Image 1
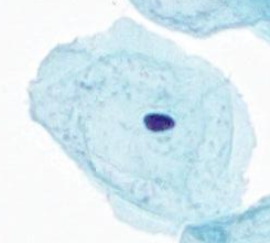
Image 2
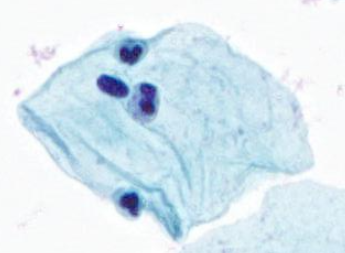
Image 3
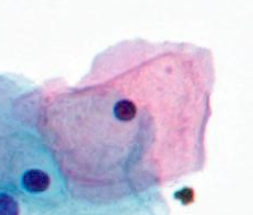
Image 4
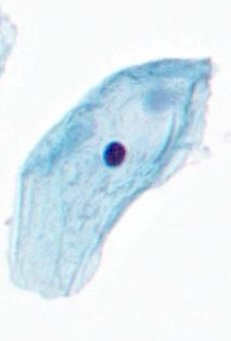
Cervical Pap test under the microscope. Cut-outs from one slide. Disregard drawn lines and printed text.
Image 1: superficial squamous cell(s)
Image 2: superficial squamous cell(s)
Image 3: superficial squamous cell(s)
Image 4: superficial squamous cell(s)